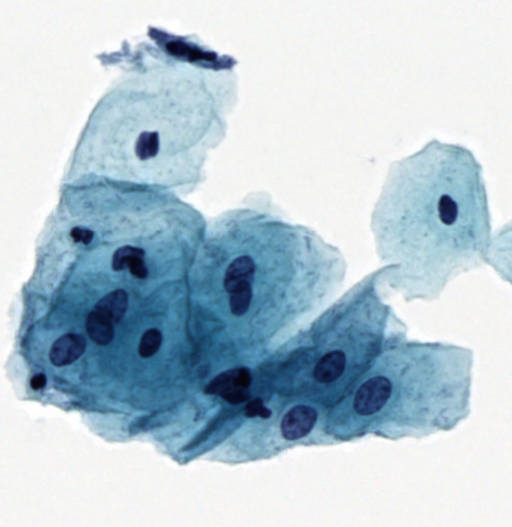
Cervical Pap test under the microscope.
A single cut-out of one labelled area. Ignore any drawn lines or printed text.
Finding: intermediate squamous cell(s)
Category: normal cellular component